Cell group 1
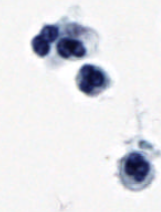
Cervical cytology, Papanicolaou stain.
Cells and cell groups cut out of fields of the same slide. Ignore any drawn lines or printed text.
Finding: neutrophil(s)
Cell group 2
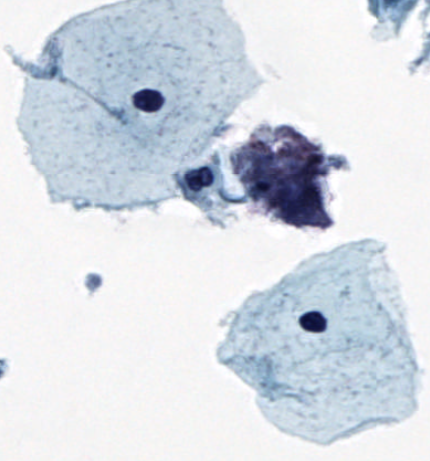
Finding: superficial squamous cell(s)
Category: normal cellular component
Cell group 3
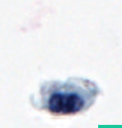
Finding: neutrophil(s)